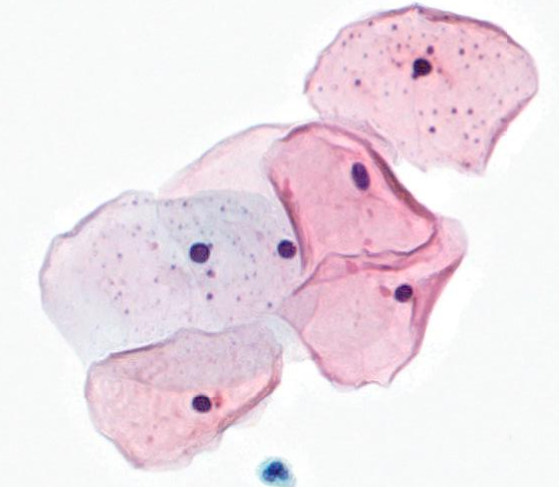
Gynecologic cytology (Pap test).
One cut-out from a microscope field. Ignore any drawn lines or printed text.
Interpretation: superficial squamous cell(s).